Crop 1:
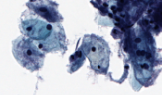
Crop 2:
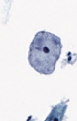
Gynecologic cytology (Pap test).
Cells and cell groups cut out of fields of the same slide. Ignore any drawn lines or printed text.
{"crop_1": "Gardnerella vaginalis", "crop_2": "Gardnerella vaginalis"}